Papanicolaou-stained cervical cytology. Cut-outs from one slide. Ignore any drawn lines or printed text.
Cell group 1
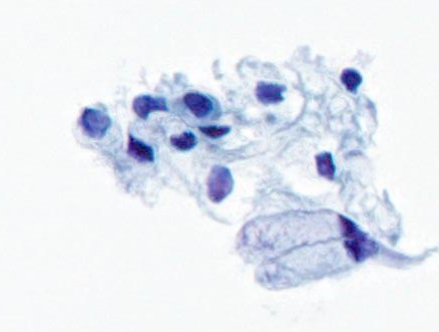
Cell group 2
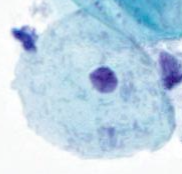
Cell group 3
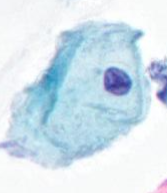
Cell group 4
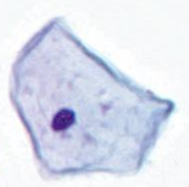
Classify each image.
Cell group 1: endocervical cell(s)
Cell group 2: intermediate squamous cell(s)
Cell group 3: intermediate squamous cell(s)
Cell group 4: atypical squamous cells of undetermined significance (ASC-US)